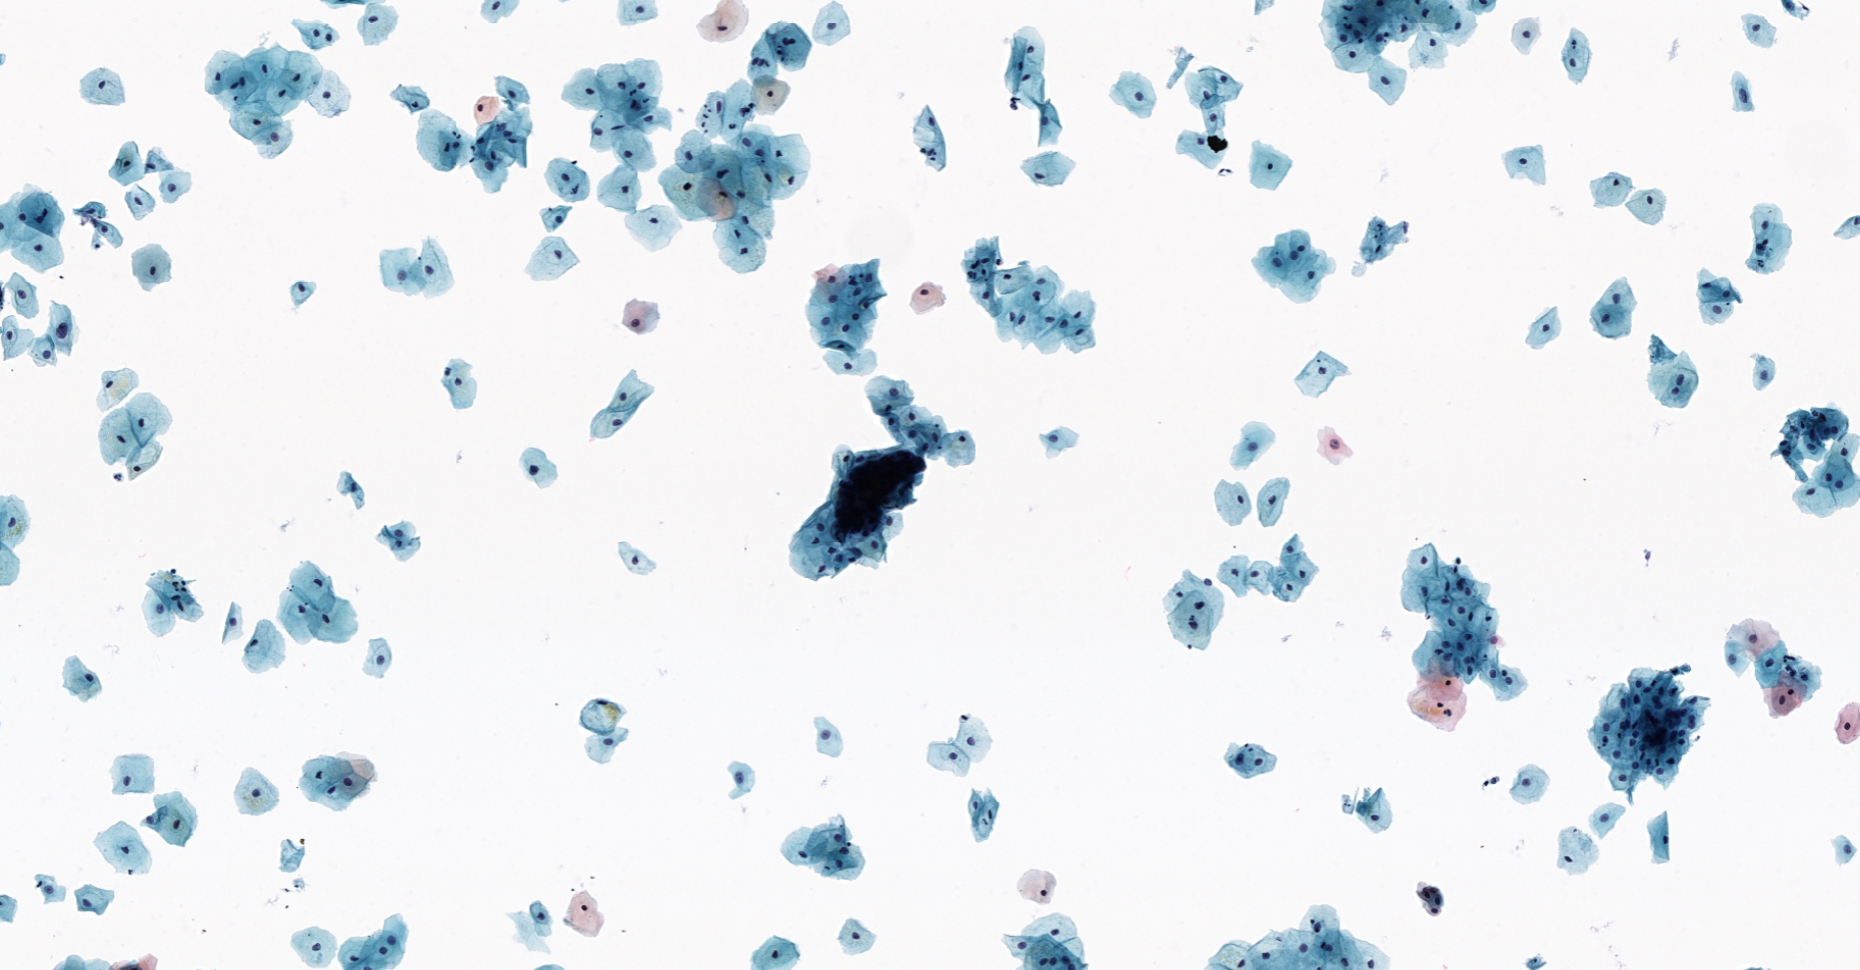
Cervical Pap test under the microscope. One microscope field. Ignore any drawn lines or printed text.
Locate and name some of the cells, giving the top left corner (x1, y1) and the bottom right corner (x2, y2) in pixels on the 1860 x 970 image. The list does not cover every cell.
- x1=41, y1=294, x2=83, y2=352: atypical squamous cells of undetermined significance (ASC-US)
- x1=787, y1=431, x2=979, y2=582: ASC-H